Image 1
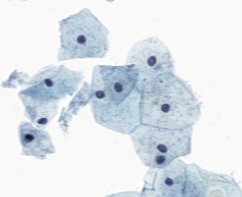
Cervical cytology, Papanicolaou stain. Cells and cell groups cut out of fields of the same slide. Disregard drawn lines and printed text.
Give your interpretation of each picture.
Seen here: intermediate squamous cell(s) (category: normal cellular component).
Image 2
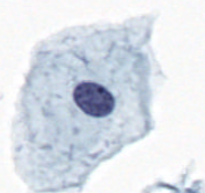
The finding here is intermediate squamous cell(s).
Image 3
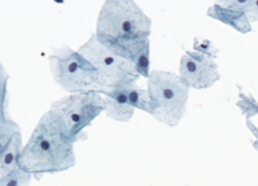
The finding here is intermediate squamous cell(s).
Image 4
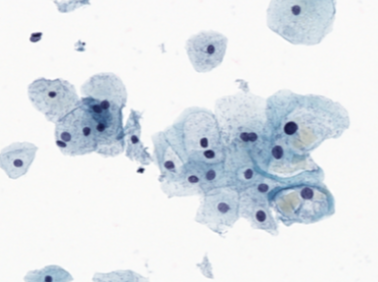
Seen here: intermediate squamous cell(s) (category: normal cellular component).
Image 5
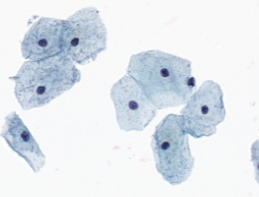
This shows intermediate squamous cell(s).